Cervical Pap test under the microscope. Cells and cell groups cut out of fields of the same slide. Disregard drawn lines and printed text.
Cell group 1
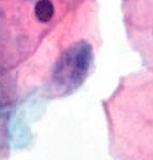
Interpretation: Trichomonas vaginalis.
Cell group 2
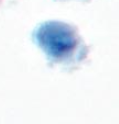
Read as Trichomonas vaginalis.
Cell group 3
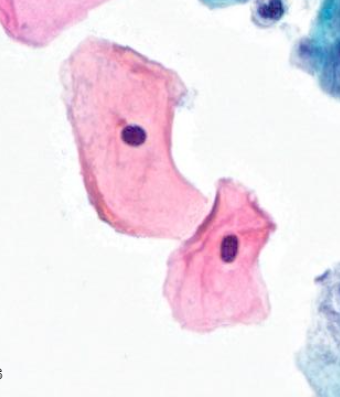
Interpretation: superficial squamous cell(s).
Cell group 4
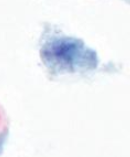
The finding here is Trichomonas vaginalis.
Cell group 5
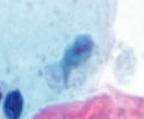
Trichomonas vaginalis.